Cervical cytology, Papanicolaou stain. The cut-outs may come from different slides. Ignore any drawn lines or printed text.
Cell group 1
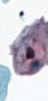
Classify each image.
Atypical squamous cells of undetermined significance (ASC-US). Category: epithelial cell abnormality, squamous.
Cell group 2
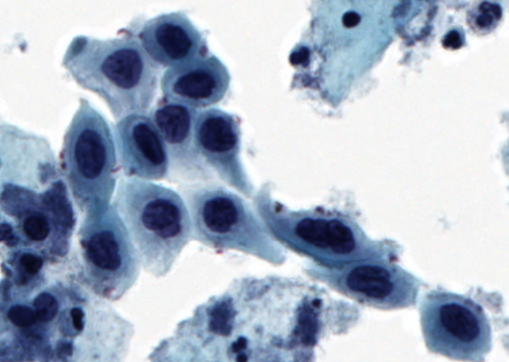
Read as high-grade squamous intraepithelial lesion (HSIL).
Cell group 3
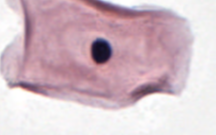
Superficial squamous cell(s).
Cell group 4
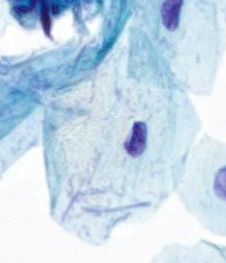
Interpretation: atypical squamous cells of undetermined significance (ASC-US).